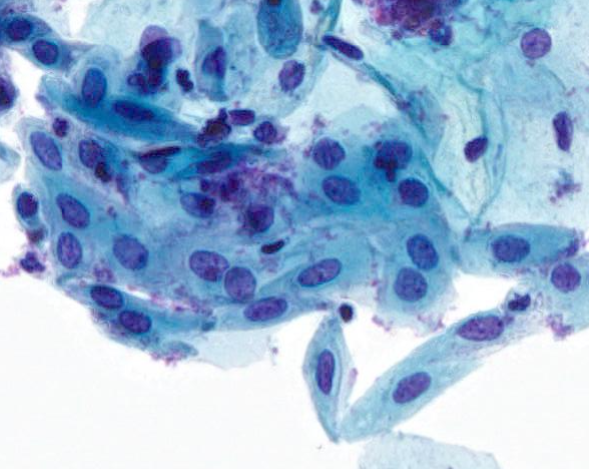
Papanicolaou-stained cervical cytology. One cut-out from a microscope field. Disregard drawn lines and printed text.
Finding: squamous metaplasia
Category: non-neoplastic finding